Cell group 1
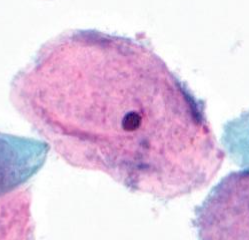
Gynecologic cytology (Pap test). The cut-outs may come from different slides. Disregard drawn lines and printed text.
Seen here: superficial squamous cell(s) (category: normal cellular component).
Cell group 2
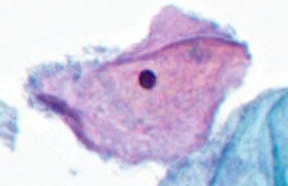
Read as shift in flora suggestive of bacterial vaginosis.
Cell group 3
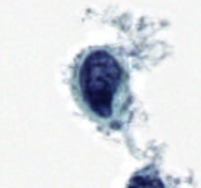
HSIL. Category: epithelial cell abnormality, squamous.